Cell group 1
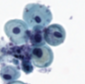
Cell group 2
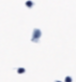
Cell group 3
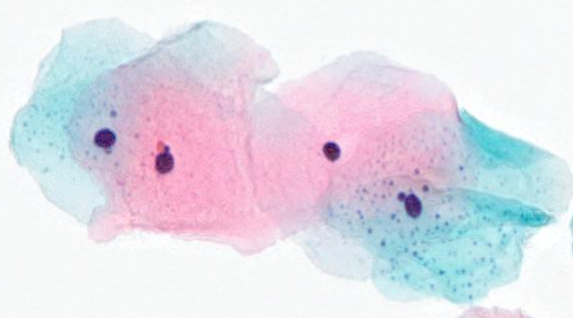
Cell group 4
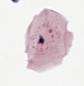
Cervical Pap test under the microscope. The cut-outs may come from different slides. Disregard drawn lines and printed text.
Cell group 1: parabasal cell(s)
Cell group 2: Trichomonas vaginalis
Cell group 3: superficial squamous cell(s)
Cell group 4: superficial squamous cell(s)